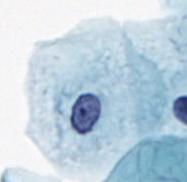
Pap test, light microscopy.
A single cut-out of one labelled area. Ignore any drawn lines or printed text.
Intermediate squamous cell(s).